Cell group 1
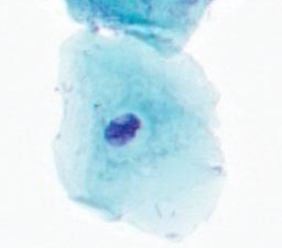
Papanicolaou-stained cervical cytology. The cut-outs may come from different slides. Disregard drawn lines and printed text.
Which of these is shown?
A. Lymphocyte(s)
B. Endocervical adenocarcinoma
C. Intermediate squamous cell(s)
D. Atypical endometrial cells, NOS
C. Intermediate squamous cell(s)
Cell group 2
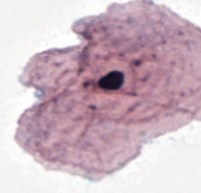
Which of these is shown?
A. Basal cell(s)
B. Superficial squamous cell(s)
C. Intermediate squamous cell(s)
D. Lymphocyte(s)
B. Superficial squamous cell(s)
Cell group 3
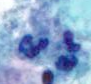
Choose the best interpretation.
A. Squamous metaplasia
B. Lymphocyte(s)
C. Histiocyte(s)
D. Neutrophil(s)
D. Neutrophil(s)